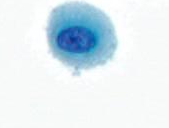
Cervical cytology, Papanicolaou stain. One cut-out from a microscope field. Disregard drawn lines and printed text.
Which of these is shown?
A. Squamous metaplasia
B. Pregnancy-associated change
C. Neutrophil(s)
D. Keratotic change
A. Squamous metaplasia